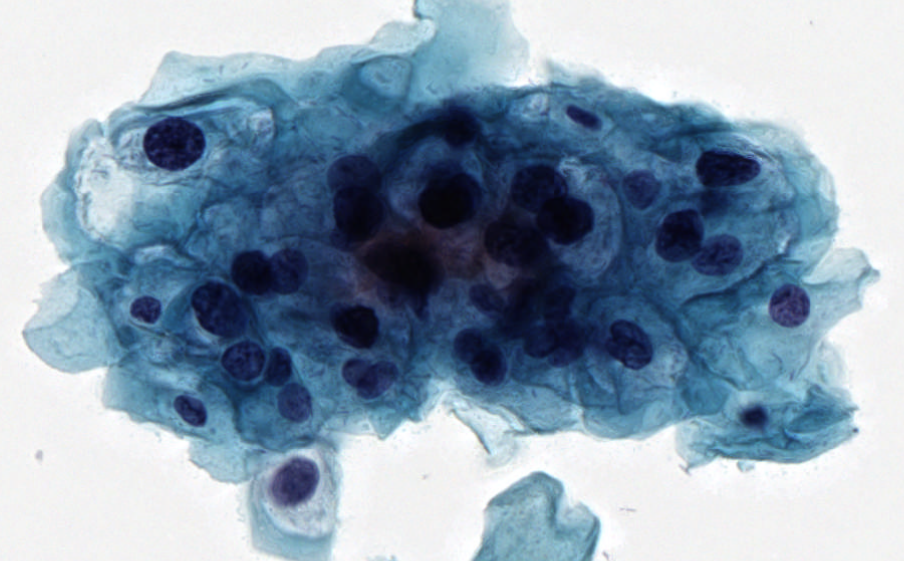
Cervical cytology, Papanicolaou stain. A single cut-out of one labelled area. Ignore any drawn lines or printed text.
This shows LSIL.